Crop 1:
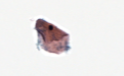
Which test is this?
Papanicolaou-stained cervical cytology.
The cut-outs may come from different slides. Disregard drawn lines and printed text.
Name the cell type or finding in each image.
This shows superficial squamous cell(s).
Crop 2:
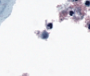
Read as Trichomonas vaginalis.
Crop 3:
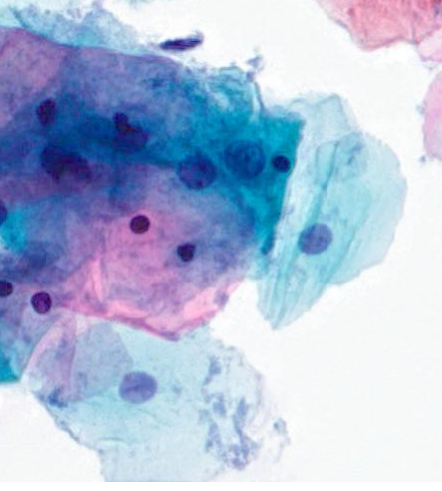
This shows intermediate squamous cell(s).
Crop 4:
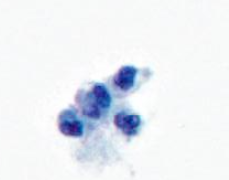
This shows neutrophil(s).
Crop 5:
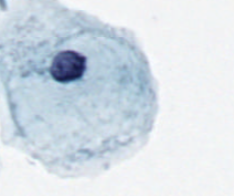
This shows intermediate squamous cell(s).
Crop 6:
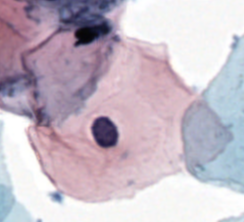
Superficial squamous cell(s).